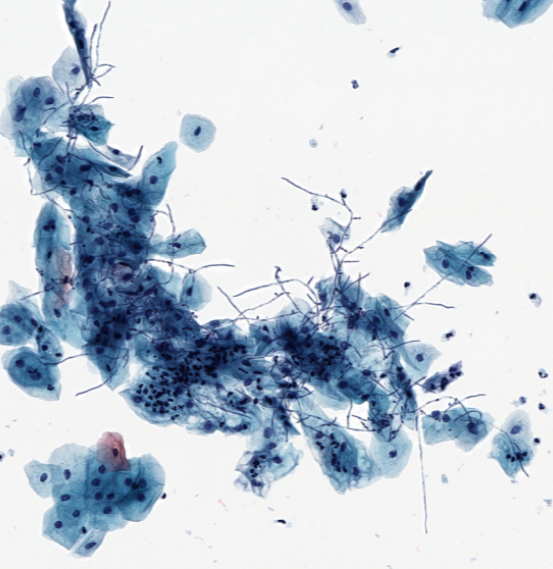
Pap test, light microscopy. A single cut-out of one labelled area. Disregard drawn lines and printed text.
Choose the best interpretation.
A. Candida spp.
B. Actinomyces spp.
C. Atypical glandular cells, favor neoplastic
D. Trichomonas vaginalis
A. Candida spp.